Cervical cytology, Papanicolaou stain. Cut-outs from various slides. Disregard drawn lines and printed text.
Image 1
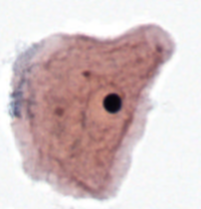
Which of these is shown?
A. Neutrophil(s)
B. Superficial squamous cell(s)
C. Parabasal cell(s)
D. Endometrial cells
B. Superficial squamous cell(s)
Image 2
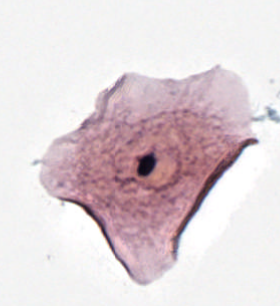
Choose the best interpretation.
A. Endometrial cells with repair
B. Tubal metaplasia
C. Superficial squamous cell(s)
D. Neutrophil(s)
C. Superficial squamous cell(s)
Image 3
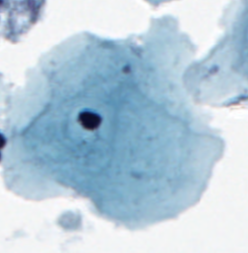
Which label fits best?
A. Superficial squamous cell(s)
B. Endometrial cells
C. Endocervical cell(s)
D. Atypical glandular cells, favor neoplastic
A. Superficial squamous cell(s)